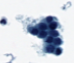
Pap test, light microscopy.
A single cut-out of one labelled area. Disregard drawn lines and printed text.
Finding: endocervical cell(s)
Category: normal cellular component